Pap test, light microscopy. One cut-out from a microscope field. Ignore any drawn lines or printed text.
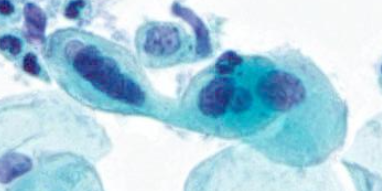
The finding here is low-grade squamous intraepithelial lesion (LSIL).